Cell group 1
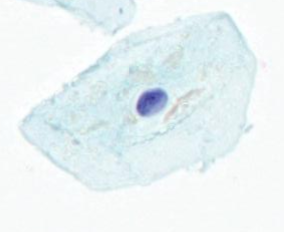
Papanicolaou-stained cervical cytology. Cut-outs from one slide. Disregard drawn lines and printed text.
This shows intermediate squamous cell(s).
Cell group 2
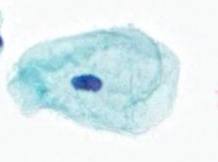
The finding here is superficial squamous cell(s).
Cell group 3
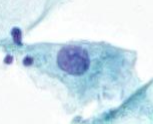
Intermediate squamous cell(s). Category: normal cellular component.
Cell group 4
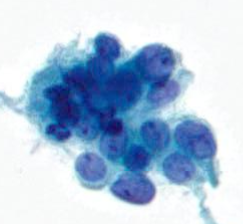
Atypical glandular cells, favor neoplastic. Category: epithelial cell abnormality, glandular.
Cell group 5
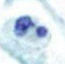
Read as polymorphonuclear neutrophil(s).